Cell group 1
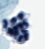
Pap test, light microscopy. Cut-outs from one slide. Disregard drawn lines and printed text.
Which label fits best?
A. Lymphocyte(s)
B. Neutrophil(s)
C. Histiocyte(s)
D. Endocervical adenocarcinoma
B. Neutrophil(s)
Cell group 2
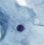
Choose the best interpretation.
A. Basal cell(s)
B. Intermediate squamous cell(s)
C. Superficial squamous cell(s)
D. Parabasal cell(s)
B. Intermediate squamous cell(s)